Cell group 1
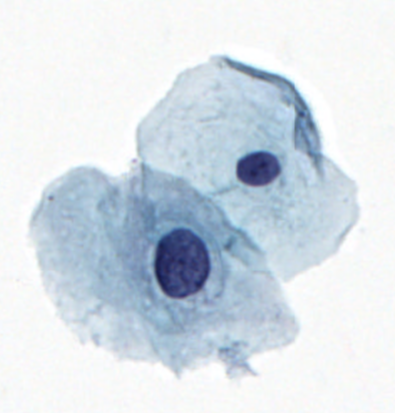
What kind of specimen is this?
Cervical cytology, Papanicolaou stain.
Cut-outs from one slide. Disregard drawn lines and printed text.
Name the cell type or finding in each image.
Seen here: squamous cell(s) with repair (category: non-neoplastic finding).
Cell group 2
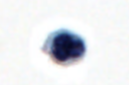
Interpretation: polymorphonuclear neutrophil(s).
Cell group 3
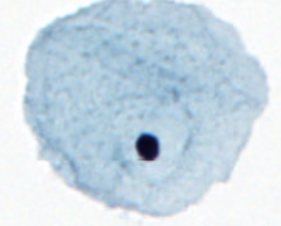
The finding here is superficial squamous cell(s).
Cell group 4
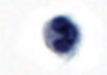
This shows polymorphonuclear neutrophil(s).
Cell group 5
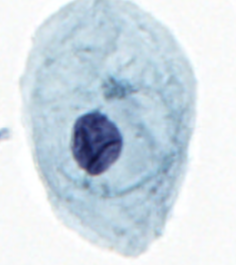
Seen here: intermediate squamous cell(s) (category: normal cellular component).
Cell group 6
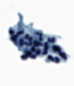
Read as polymorphonuclear neutrophil(s).